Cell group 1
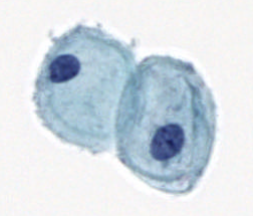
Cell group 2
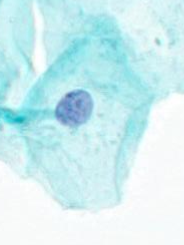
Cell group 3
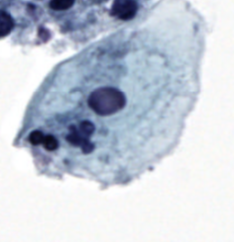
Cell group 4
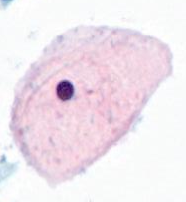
Papanicolaou-stained cervical cytology.
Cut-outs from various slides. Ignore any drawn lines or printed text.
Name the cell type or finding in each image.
Cell group 1: parabasal cell(s)
Cell group 2: intermediate squamous cell(s)
Cell group 3: intermediate squamous cell(s)
Cell group 4: superficial squamous cell(s)